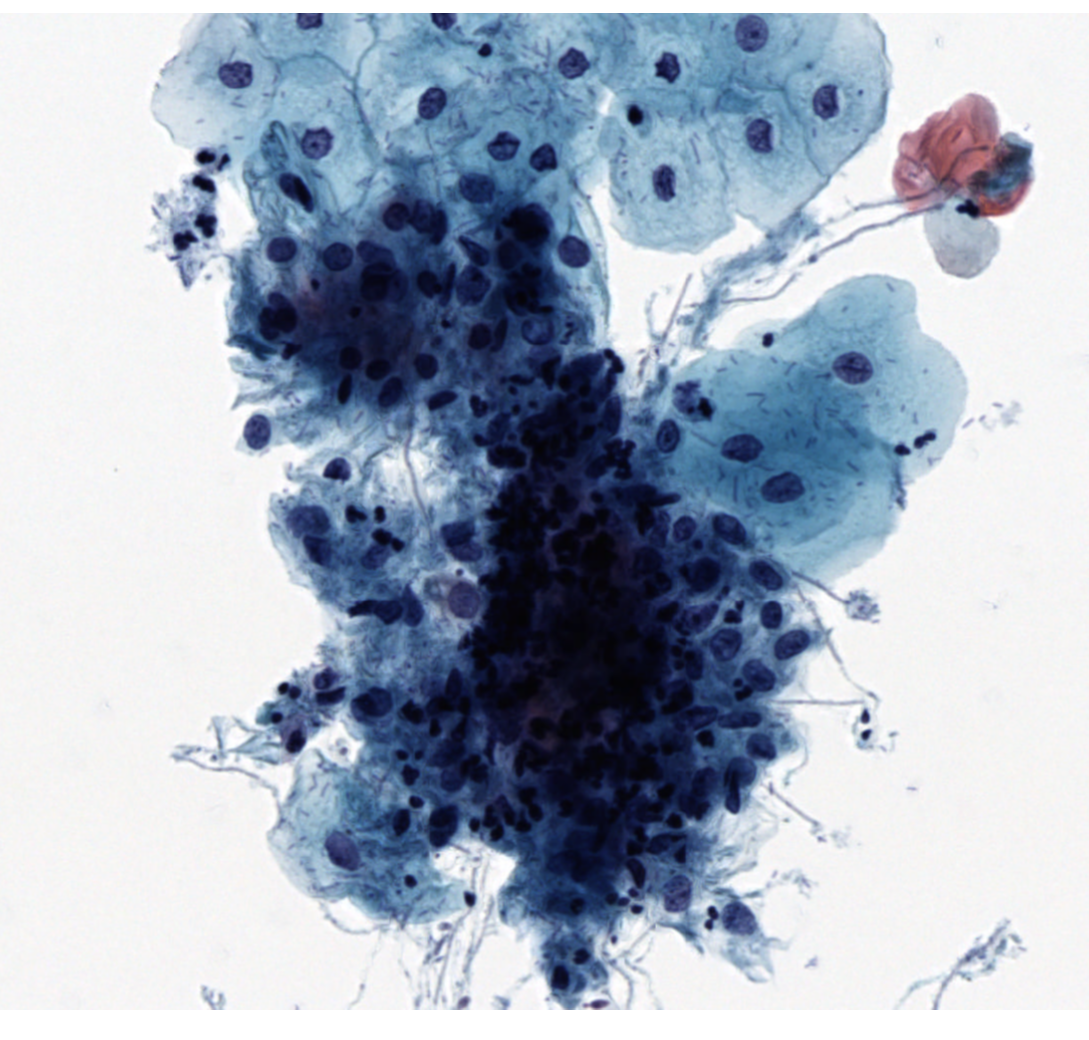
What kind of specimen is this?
Cervical Pap test under the microscope.
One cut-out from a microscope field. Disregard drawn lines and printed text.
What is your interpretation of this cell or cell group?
This shows Candida spp.